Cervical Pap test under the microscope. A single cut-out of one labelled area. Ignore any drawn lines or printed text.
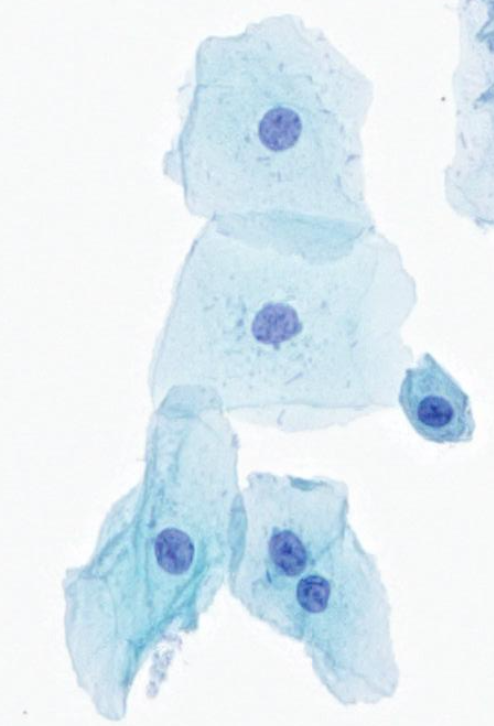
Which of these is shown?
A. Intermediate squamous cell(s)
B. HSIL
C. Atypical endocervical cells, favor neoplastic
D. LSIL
A. Intermediate squamous cell(s)